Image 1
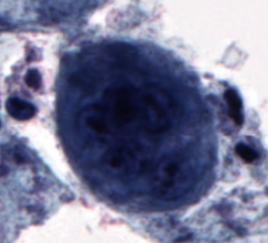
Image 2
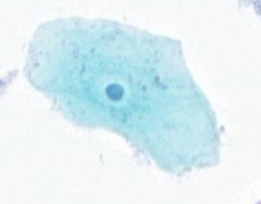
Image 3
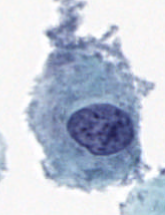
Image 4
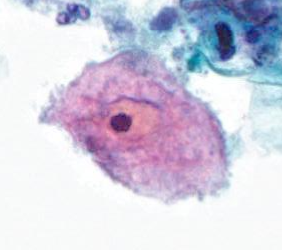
Cervical Pap test under the microscope.
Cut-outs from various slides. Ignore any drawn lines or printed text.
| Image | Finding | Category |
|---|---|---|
| 1 | cellular changes consistent with herpes simplex virus | organism |
| 2 | superficial squamous cell(s) | normal cellular component |
| 3 | ASC-H | epithelial cell abnormality, squamous |
| 4 | superficial squamous cell(s) | normal cellular component |